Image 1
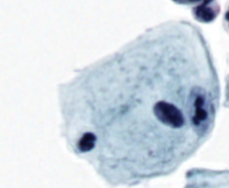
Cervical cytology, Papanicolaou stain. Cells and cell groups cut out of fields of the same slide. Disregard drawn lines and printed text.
Read as intermediate squamous cell(s).
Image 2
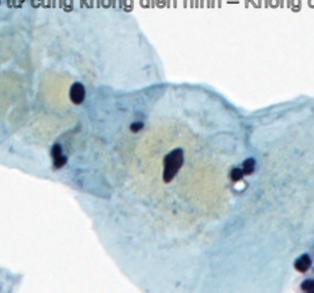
This shows superficial squamous cell(s).
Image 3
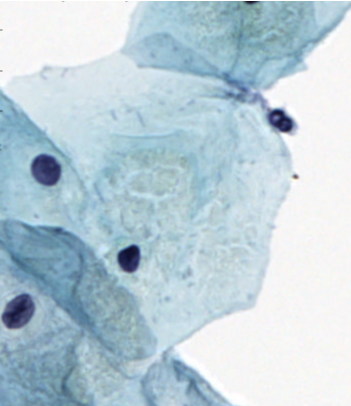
Read as superficial squamous cell(s).
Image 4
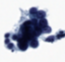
Read as high-grade squamous intraepithelial lesion (HSIL).
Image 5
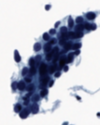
Atypical squamous cells, cannot exclude HSIL (ASC-H).
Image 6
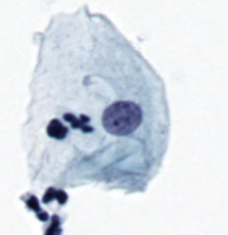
Intermediate squamous cell(s). Category: normal cellular component.
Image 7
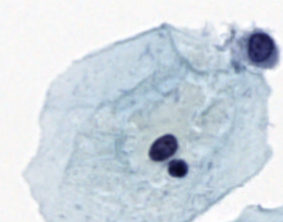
Intermediate squamous cell(s).
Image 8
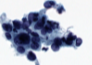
High-grade squamous intraepithelial lesion (HSIL). Category: epithelial cell abnormality, squamous.